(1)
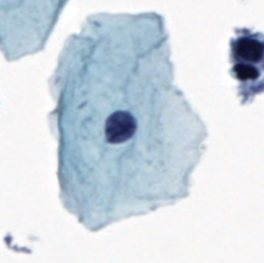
Cervical Pap test under the microscope.
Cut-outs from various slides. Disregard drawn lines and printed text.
The finding here is intermediate squamous cell(s).
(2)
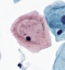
Superficial squamous cell(s).
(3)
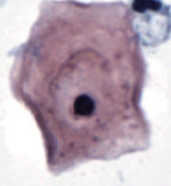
Read as superficial squamous cell(s).
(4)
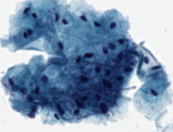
Interpretation: fungal organisms morphologically consistent with Candida spp.